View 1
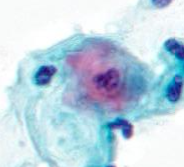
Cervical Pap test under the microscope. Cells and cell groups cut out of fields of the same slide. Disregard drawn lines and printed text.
Superficial squamous cell(s).
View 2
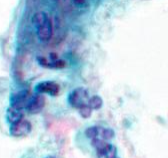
Polymorphonuclear neutrophil(s).
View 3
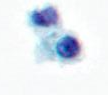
Interpretation: polymorphonuclear neutrophil(s).
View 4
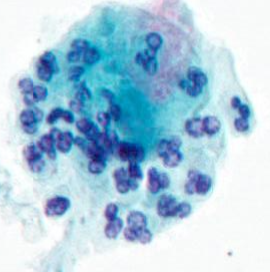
Read as polymorphonuclear neutrophil(s).
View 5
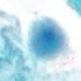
The finding here is Trichomonas vaginalis.